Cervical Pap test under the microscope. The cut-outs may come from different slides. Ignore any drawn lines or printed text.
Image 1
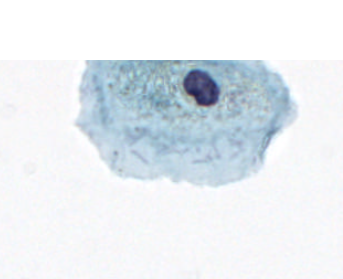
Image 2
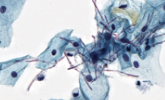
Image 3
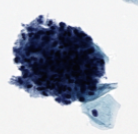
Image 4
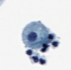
Image 1: intermediate squamous cell(s)
Image 2: fungal organisms morphologically consistent with Candida spp.
Image 3: neutrophil(s)
Image 4: parabasal cell(s)